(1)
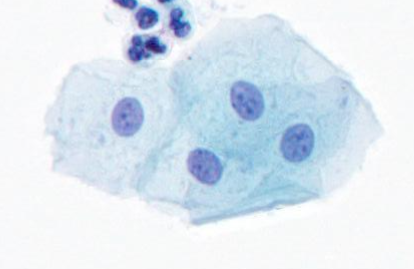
Papanicolaou-stained cervical cytology.
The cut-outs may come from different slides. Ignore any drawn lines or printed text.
The finding here is intermediate squamous cell(s).
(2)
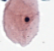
Superficial squamous cell(s).